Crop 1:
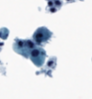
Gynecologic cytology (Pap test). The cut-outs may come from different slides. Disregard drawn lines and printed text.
Finding: squamous metaplasia
Category: non-neoplastic finding
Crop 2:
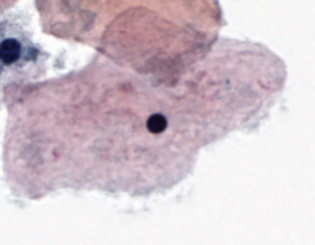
Finding: superficial squamous cell(s)
Category: normal cellular component
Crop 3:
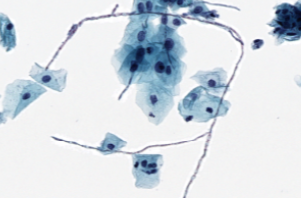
Finding: Candida spp.
Category: organism
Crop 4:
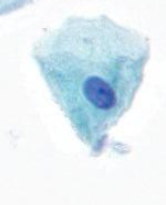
Finding: intermediate squamous cell(s)
Category: normal cellular component
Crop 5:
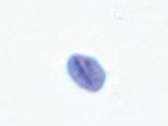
Finding: lymphocyte(s)